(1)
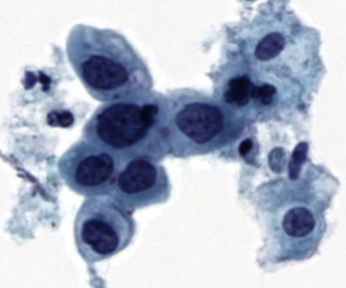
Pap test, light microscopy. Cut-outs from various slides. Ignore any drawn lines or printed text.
ASC-H. Category: epithelial cell abnormality, squamous.
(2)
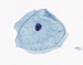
Intermediate squamous cell(s). Category: normal cellular component.
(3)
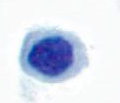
Read as high-grade squamous intraepithelial lesion (HSIL).